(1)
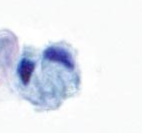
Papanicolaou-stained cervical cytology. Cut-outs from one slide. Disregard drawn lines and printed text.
Interpretation: endocervical glandular cell(s).
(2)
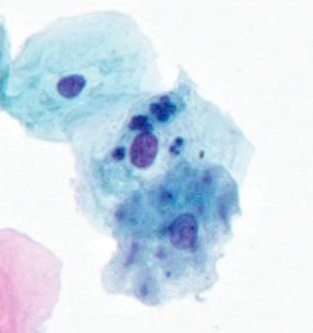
Read as Trichomonas vaginalis.
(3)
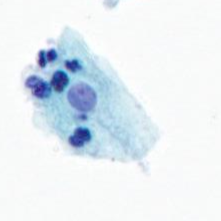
Seen here: intermediate squamous cell(s) (category: normal cellular component).
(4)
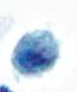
Interpretation: Trichomonas vaginalis.
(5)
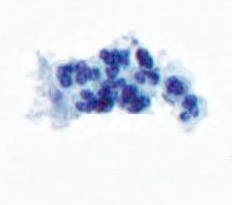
Polymorphonuclear neutrophil(s).